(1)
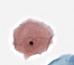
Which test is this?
Cervical cytology, Papanicolaou stain.
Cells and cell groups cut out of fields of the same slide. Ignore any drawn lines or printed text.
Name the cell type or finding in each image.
Seen here: superficial squamous cell(s) (category: normal cellular component).
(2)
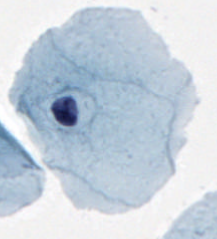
Seen here: intermediate squamous cell(s) (category: normal cellular component).
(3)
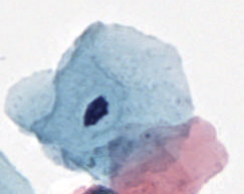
Intermediate squamous cell(s). Category: normal cellular component.
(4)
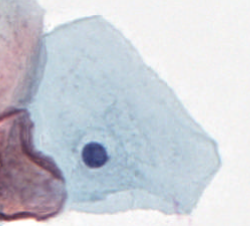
Interpretation: intermediate squamous cell(s).
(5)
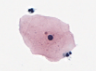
Superficial squamous cell(s).
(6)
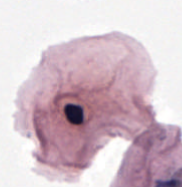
Read as superficial squamous cell(s).